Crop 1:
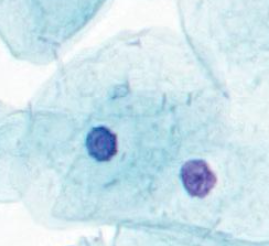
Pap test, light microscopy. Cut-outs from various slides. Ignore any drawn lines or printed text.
Read as superficial squamous cell(s).
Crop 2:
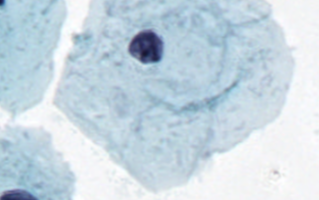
The finding here is intermediate squamous cell(s).
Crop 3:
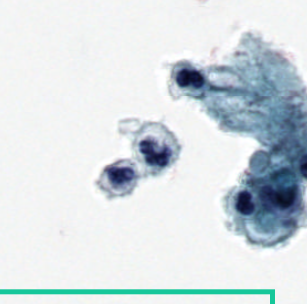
The finding here is polymorphonuclear neutrophil(s).
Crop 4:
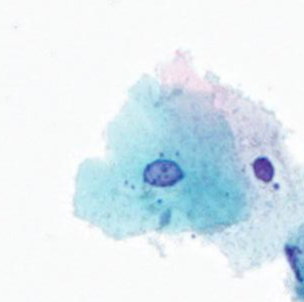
Read as intermediate squamous cell(s).
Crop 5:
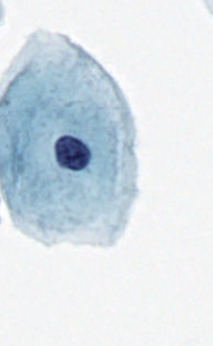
Parabasal cell(s). Category: normal cellular component.
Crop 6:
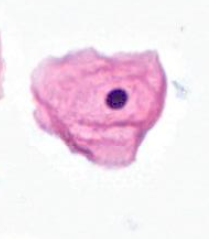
Interpretation: superficial squamous cell(s).